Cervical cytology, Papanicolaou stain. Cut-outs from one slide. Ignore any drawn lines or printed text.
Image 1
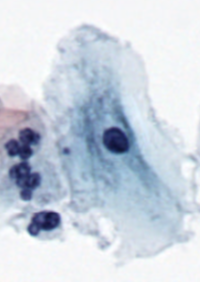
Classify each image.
The finding here is superficial squamous cell(s).
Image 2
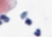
This shows Trichomonas vaginalis.
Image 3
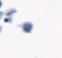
Seen here: Trichomonas vaginalis (category: organism).
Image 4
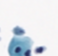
Interpretation: Trichomonas vaginalis.